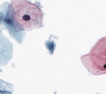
Gynecologic cytology (Pap test).
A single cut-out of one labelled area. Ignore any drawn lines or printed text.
This shows Trichomonas vaginalis.